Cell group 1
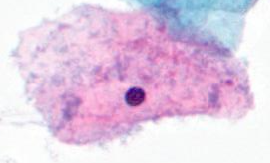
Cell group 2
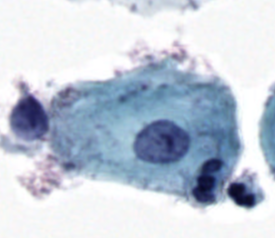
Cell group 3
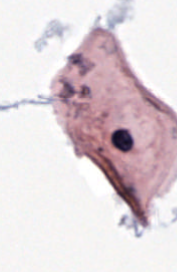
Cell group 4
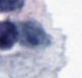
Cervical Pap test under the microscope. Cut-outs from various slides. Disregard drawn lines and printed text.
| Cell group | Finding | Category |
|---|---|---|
| 1 | shift in flora suggestive of bacterial vaginosis | organism |
| 2 | squamous metaplasia | non-neoplastic finding |
| 3 | superficial squamous cell(s) | normal cellular component |
| 4 | Trichomonas vaginalis | organism |